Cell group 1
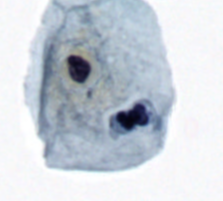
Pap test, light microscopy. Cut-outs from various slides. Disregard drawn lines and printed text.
This shows intermediate squamous cell(s).
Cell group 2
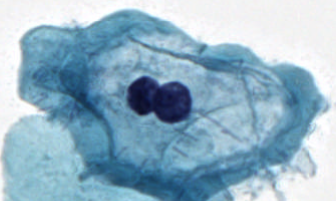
LSIL.
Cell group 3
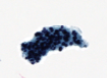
Read as neutrophil(s).
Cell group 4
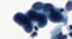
Interpretation: endometrial cells.
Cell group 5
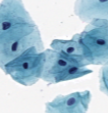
Seen here: intermediate squamous cell(s) (category: normal cellular component).
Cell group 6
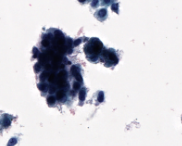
Read as squamous cell carcinoma.
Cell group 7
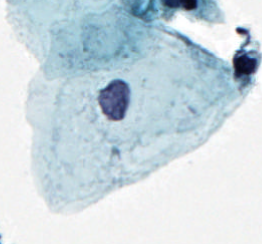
Seen here: intermediate squamous cell(s) (category: normal cellular component).
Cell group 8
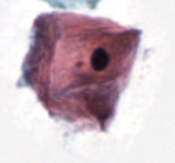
Read as superficial squamous cell(s).